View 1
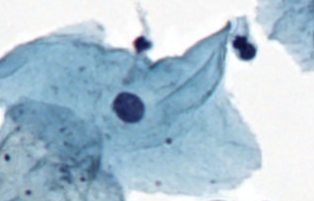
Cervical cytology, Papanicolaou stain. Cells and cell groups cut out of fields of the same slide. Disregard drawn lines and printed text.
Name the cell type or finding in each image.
Intermediate squamous cell(s).
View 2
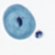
Squamous metaplasia.